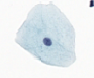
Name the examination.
Papanicolaou-stained cervical cytology.
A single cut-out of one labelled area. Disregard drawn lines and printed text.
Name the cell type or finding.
The finding here is superficial squamous cell(s).